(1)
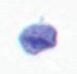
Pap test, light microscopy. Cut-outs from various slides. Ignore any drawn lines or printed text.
Interpretation: lymphocyte(s).
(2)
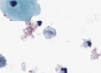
Trichomonas vaginalis.
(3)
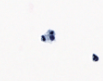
Neutrophil(s).